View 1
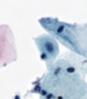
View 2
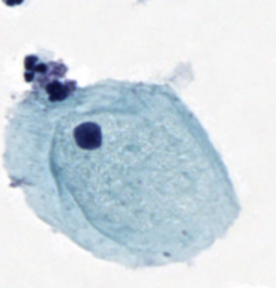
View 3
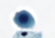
Pap test, light microscopy.
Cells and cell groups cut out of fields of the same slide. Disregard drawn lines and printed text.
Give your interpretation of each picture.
View 1: squamous metaplasia
View 2: intermediate squamous cell(s)
View 3: squamous metaplasia